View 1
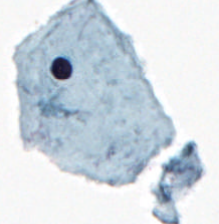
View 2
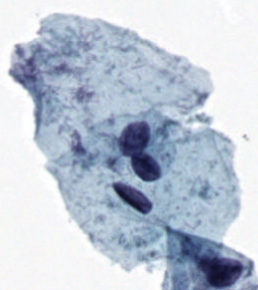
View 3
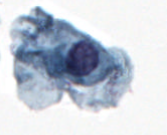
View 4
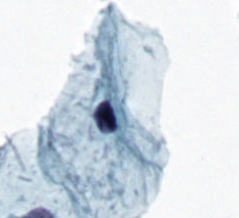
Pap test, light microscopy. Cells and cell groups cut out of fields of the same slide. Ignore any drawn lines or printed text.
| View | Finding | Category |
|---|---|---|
| 1 | superficial squamous cell(s) | normal cellular component |
| 2 | intermediate squamous cell(s) | normal cellular component |
| 3 | intermediate squamous cell(s) | normal cellular component |
| 4 | intermediate squamous cell(s) | normal cellular component |